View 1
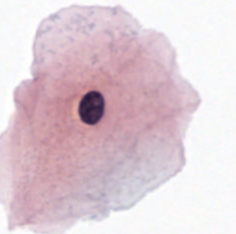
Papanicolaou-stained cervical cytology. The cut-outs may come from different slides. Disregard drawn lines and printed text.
Read as superficial squamous cell(s).
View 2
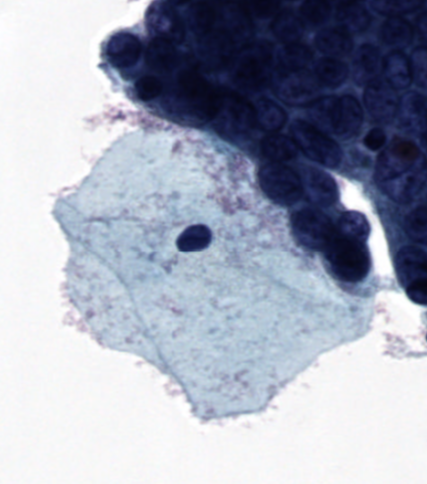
The finding here is superficial squamous cell(s).
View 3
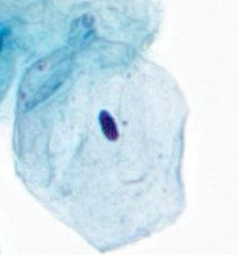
This shows superficial squamous cell(s).